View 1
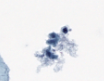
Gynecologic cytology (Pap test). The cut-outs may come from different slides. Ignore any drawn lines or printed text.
Finding: Trichomonas vaginalis
Category: organism
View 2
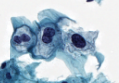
Finding: LSIL
Category: epithelial cell abnormality, squamous
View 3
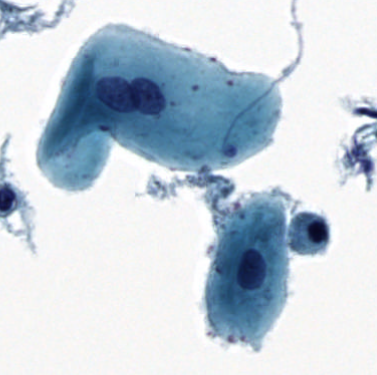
Finding: parabasal cell(s)
Category: normal cellular component
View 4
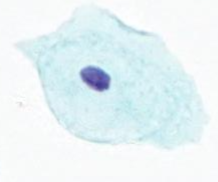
Finding: superficial squamous cell(s)
Category: normal cellular component
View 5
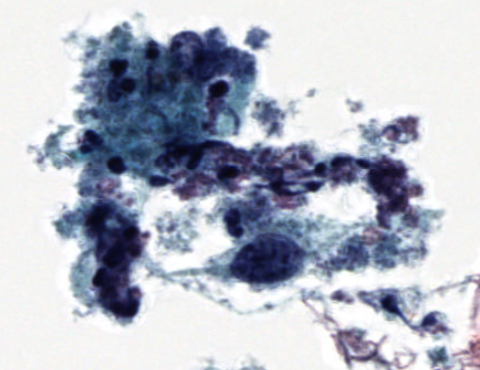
Finding: squamous cell carcinoma
Category: epithelial cell abnormality, squamous